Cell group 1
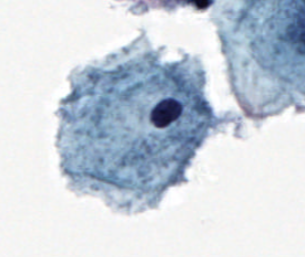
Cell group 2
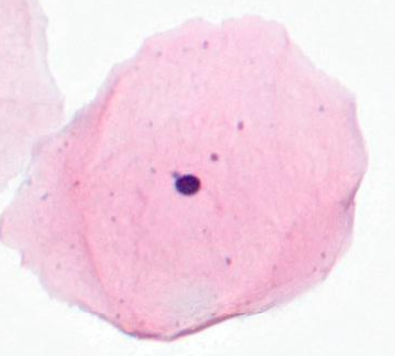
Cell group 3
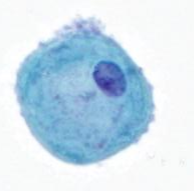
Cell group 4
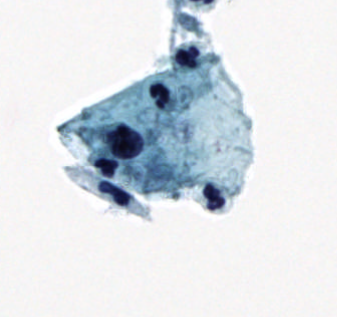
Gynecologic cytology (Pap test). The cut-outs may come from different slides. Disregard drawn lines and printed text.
{"cell_group_1": "Gardnerella vaginalis", "cell_group_2": "superficial squamous cell(s)", "cell_group_3": "Gardnerella vaginalis", "cell_group_4": "intermediate squamous cell(s)"}